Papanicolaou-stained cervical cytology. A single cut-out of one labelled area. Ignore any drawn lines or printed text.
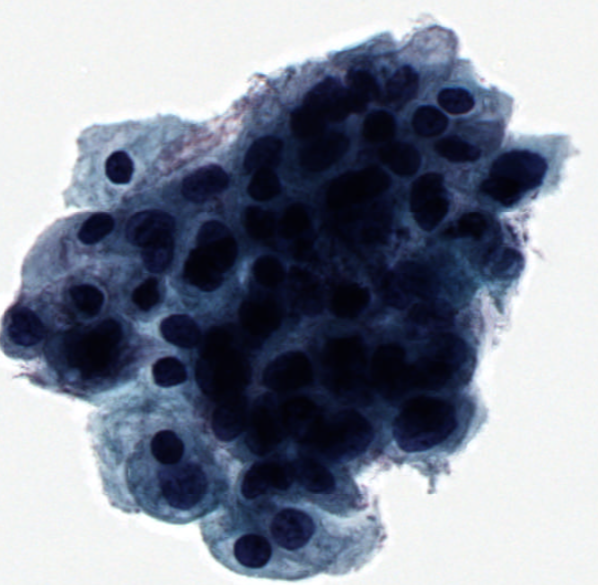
Read as high-grade squamous intraepithelial lesion (HSIL).